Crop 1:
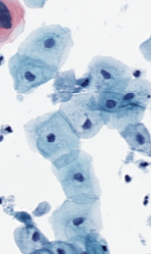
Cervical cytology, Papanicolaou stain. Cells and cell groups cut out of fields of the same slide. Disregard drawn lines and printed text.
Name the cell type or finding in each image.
This shows intermediate squamous cell(s).
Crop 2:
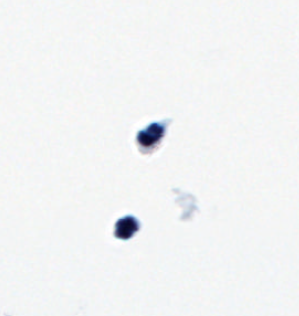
The finding here is neutrophil(s).
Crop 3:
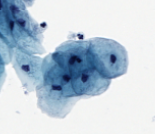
Read as intermediate squamous cell(s).
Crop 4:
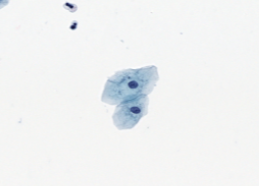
Intermediate squamous cell(s).